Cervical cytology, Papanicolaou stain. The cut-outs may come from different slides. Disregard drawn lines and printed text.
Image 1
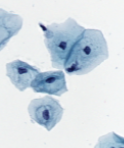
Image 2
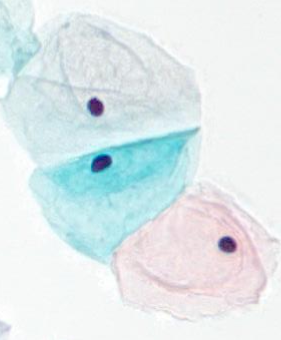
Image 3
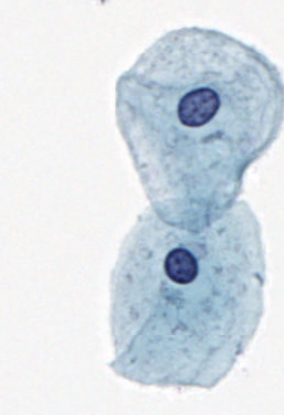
Image 1: intermediate squamous cell(s)
Image 2: superficial squamous cell(s)
Image 3: intermediate squamous cell(s)